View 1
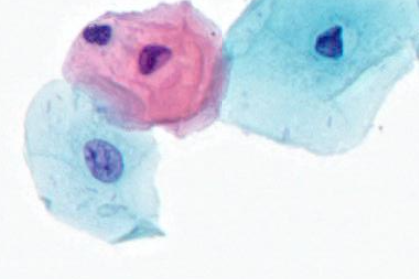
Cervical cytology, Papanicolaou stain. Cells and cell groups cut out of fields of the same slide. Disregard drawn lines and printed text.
{"finding": "intermediate squamous cell(s)", "category": "normal cellular component"}
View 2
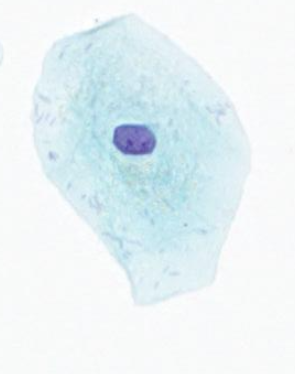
{"finding": "intermediate squamous cell(s)", "category": "normal cellular component"}
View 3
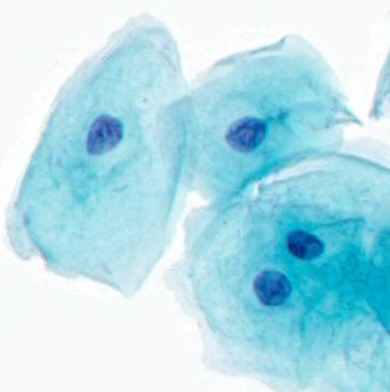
{"finding": "intermediate squamous cell(s)", "category": "normal cellular component"}
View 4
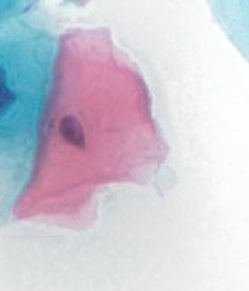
{"finding": "superficial squamous cell(s)", "category": "normal cellular component"}
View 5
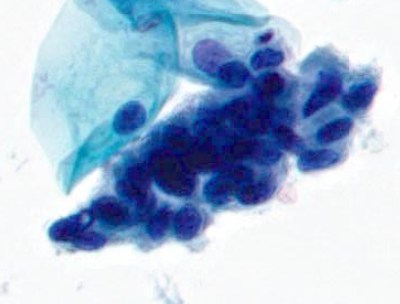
{"finding": "endocervical cell(s)", "category": "normal cellular component"}
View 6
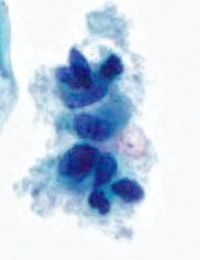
{"finding": "HSV-infected cell(s)", "category": "organism"}